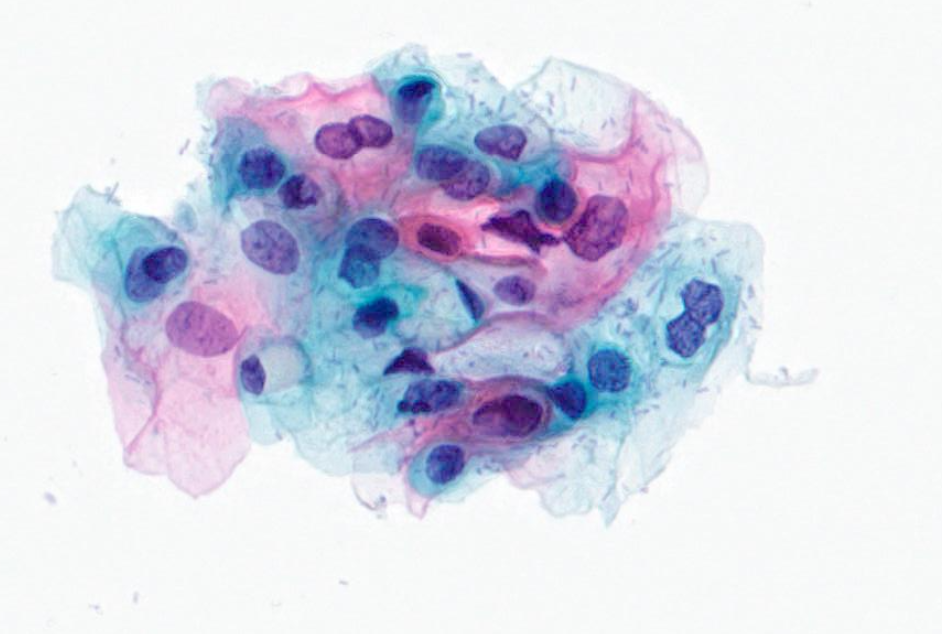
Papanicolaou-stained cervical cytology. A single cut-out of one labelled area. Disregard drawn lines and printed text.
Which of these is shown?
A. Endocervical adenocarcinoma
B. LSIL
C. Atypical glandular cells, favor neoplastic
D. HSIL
B. LSIL